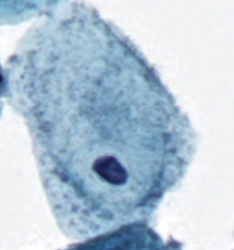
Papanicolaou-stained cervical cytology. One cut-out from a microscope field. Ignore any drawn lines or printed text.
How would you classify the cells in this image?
Seen here: intermediate squamous cell(s) (category: normal cellular component).